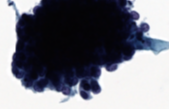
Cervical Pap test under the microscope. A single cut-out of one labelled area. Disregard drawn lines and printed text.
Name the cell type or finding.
Atypical squamous cells, cannot exclude HSIL (ASC-H). Category: epithelial cell abnormality, squamous.